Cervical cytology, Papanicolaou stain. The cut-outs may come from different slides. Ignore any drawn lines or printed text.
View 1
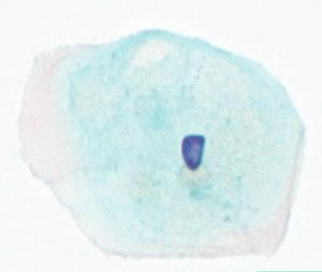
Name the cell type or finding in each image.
Interpretation: intermediate squamous cell(s).
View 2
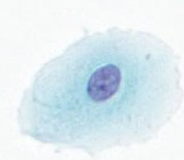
The finding here is intermediate squamous cell(s).
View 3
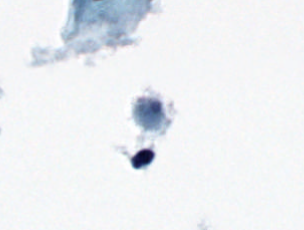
Trichomonas vaginalis. Category: organism.
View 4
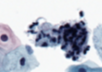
Interpretation: polymorphonuclear neutrophil(s).